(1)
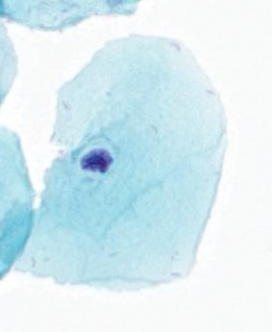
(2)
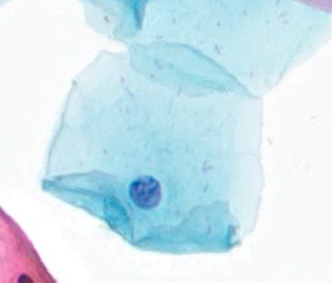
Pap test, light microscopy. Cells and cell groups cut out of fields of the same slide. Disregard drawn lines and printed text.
Image 1: intermediate squamous cell(s)
Image 2: intermediate squamous cell(s)